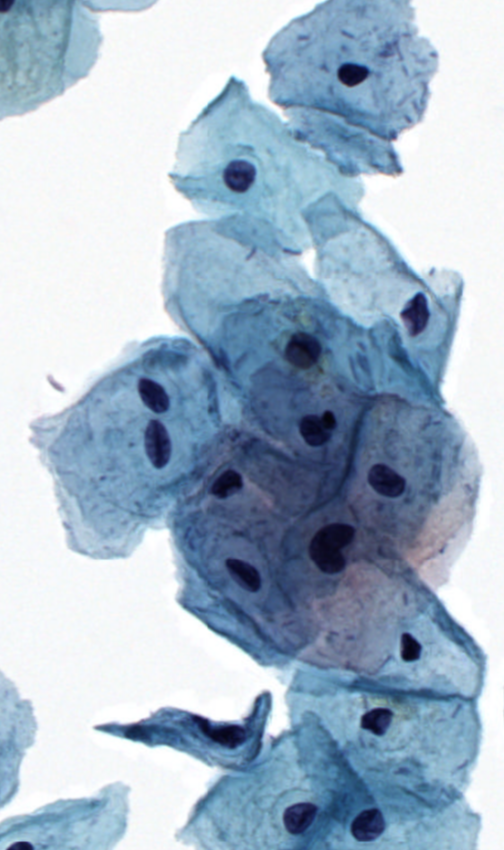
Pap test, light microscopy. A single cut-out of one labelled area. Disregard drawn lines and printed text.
Read as intermediate squamous cell(s).